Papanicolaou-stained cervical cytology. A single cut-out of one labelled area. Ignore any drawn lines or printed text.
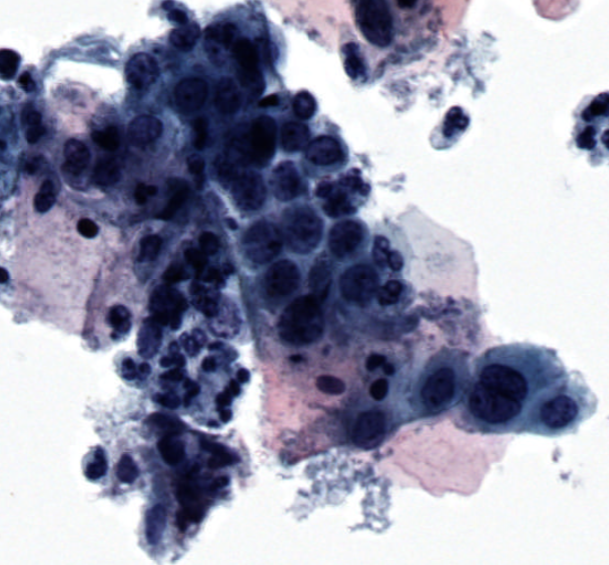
HSIL. Category: epithelial cell abnormality, squamous.